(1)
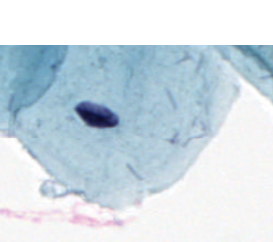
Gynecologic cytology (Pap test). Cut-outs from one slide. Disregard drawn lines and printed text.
Intermediate squamous cell(s).
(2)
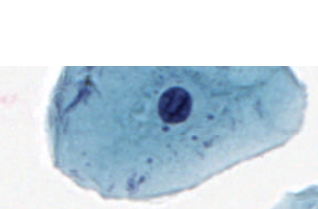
Intermediate squamous cell(s). Category: normal cellular component.
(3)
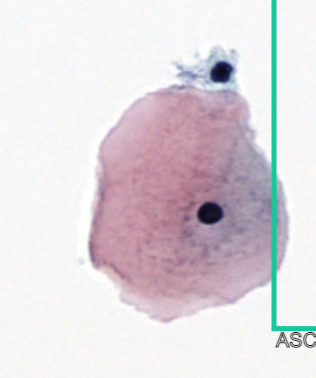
Read as superficial squamous cell(s).